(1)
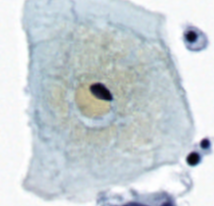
Pap test, light microscopy.
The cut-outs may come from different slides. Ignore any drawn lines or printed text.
{"finding": "superficial squamous cell(s)", "category": "normal cellular component"}
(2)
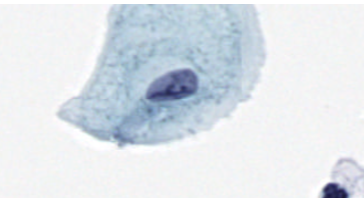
{"finding": "intermediate squamous cell(s)", "category": "normal cellular component"}
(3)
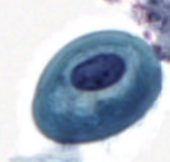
{"finding": "squamous metaplasia", "category": "non-neoplastic finding"}